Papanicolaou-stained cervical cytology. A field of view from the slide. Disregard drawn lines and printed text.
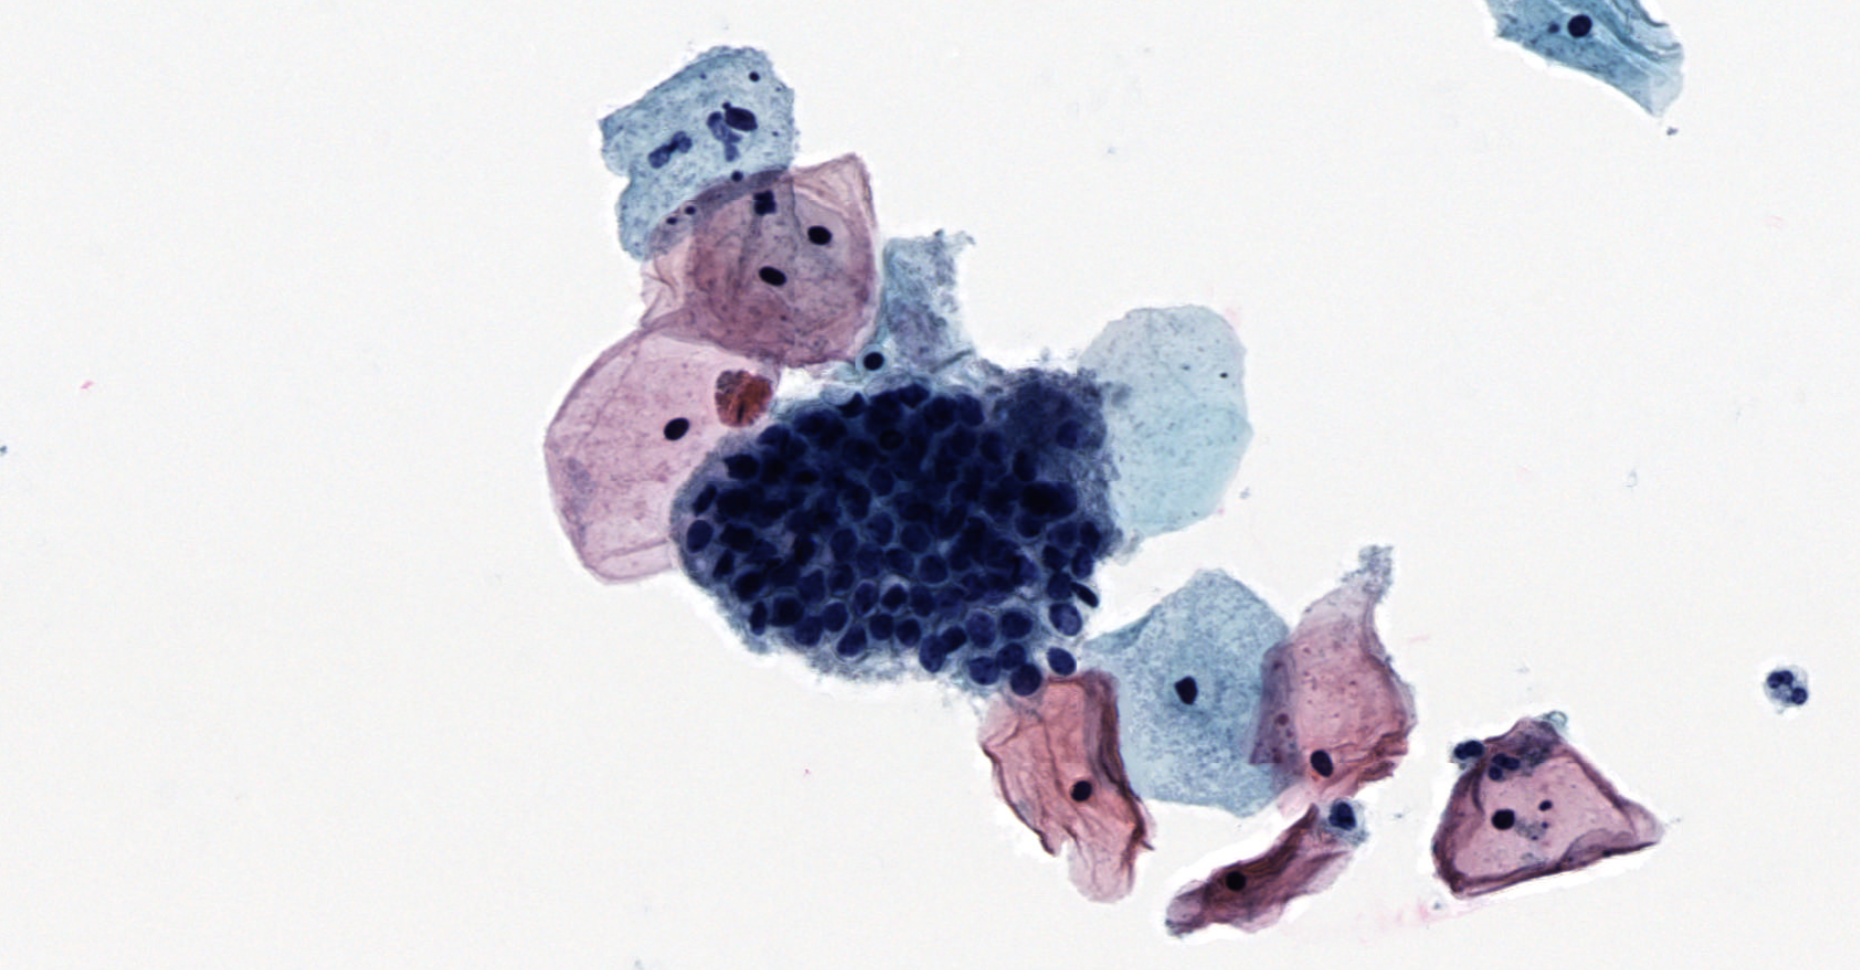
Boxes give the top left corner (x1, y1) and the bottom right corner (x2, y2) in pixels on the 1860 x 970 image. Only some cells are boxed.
Endocervical cell(s) at x1=638, y1=276, x2=1189, y2=722